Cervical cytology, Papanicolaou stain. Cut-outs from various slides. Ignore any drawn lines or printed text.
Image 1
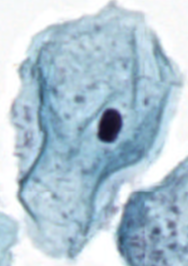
The finding here is superficial squamous cell(s).
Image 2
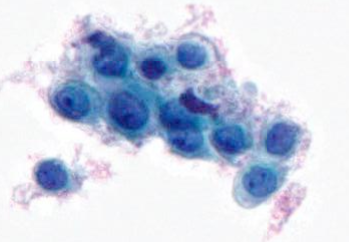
Seen here: HSIL (category: epithelial cell abnormality, squamous).
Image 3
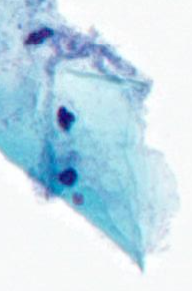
Read as superficial squamous cell(s).